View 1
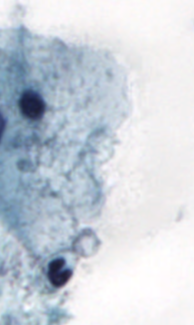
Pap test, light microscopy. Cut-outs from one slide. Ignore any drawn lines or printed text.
This shows superficial squamous cell(s).
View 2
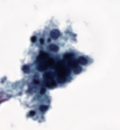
The finding here is adenocarcinoma in situ (AIS).
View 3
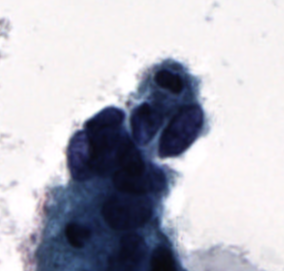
Seen here: adenocarcinoma in situ (AIS) (category: epithelial cell abnormality, glandular).
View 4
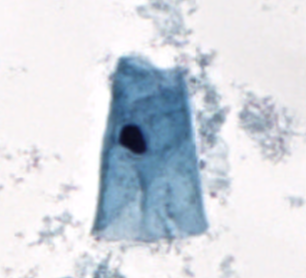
Read as superficial squamous cell(s).
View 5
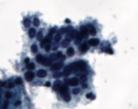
Read as adenocarcinoma in situ (AIS).